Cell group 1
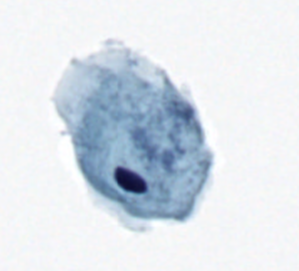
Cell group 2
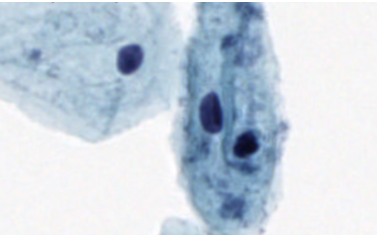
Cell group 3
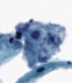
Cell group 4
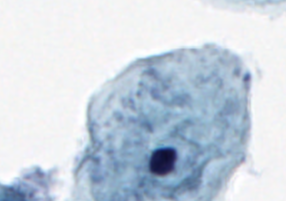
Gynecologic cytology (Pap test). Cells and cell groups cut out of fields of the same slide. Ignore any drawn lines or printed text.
Cell group 1: shift in flora suggestive of bacterial vaginosis
Cell group 2: intermediate squamous cell(s)
Cell group 3: shift in flora suggestive of bacterial vaginosis
Cell group 4: superficial squamous cell(s)